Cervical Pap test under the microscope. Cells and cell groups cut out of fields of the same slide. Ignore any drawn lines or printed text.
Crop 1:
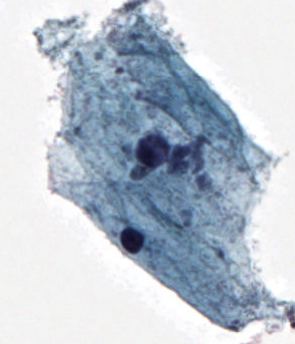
{"finding": "superficial squamous cell(s)", "category": "normal cellular component"}
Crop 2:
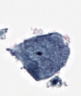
{"finding": "Gardnerella vaginalis", "category": "organism"}
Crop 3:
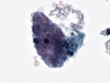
{"finding": "Gardnerella vaginalis", "category": "organism"}